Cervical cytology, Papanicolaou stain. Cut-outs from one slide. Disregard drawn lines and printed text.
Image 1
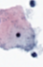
{"finding": "superficial squamous cell(s)", "category": "normal cellular component"}
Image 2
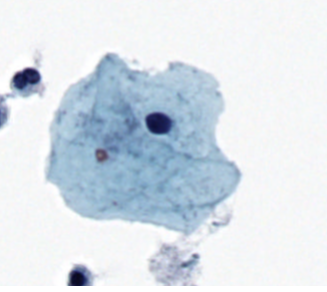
{"finding": "intermediate squamous cell(s)", "category": "normal cellular component"}
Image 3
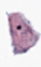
{"finding": "superficial squamous cell(s)", "category": "normal cellular component"}
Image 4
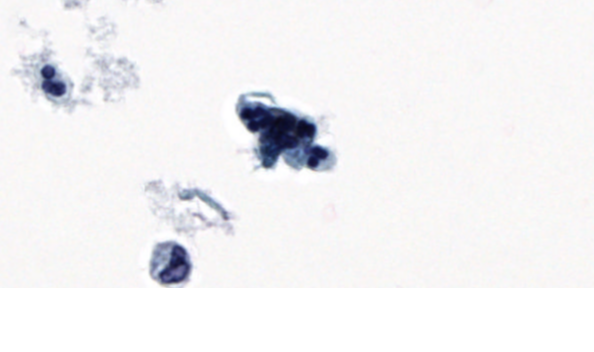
{"finding": "neutrophil(s)"}
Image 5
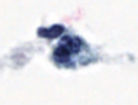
{"finding": "neutrophil(s)"}
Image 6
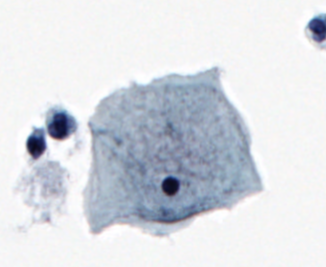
{"finding": "superficial squamous cell(s)", "category": "normal cellular component"}
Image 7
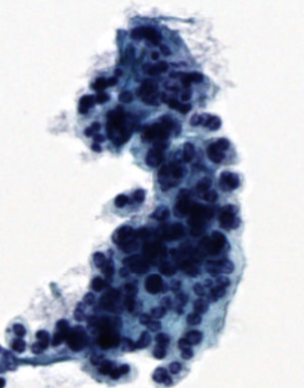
{"finding": "neutrophil(s)"}
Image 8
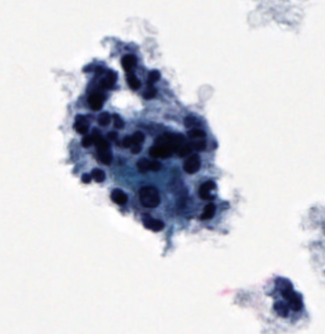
{"finding": "neutrophil(s)"}